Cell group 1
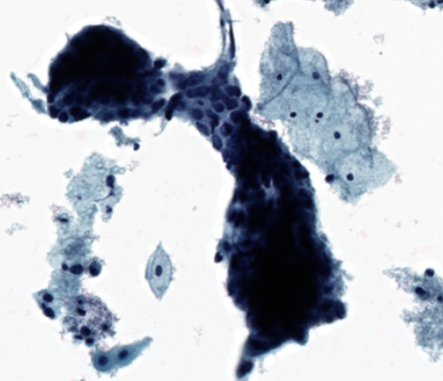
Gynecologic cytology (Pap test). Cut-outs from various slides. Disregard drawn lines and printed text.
The finding here is endometrial cells.
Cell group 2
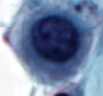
Seen here: basal cell(s) (category: normal cellular component).